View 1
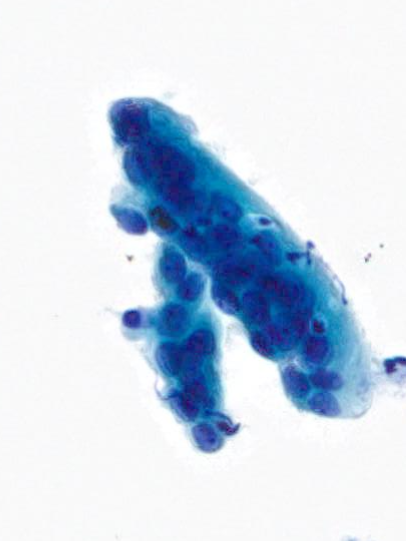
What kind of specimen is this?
Pap test, light microscopy.
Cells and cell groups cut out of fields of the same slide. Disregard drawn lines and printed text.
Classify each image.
Interpretation: endocervical cell(s).
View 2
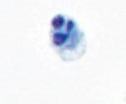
The finding here is neutrophil(s).
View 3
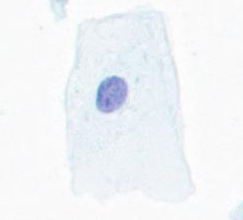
This shows intermediate squamous cell(s).
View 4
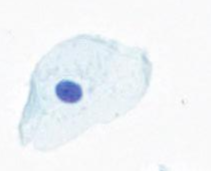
Read as intermediate squamous cell(s).
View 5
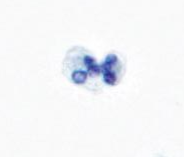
Neutrophil(s).
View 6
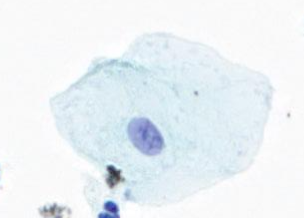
The finding here is intermediate squamous cell(s).